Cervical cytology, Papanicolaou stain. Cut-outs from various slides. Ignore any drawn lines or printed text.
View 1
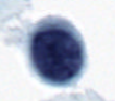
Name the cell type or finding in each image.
Seen here: high-grade squamous intraepithelial lesion (HSIL) (category: epithelial cell abnormality, squamous).
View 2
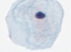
Read as intermediate squamous cell(s).
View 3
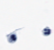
The finding here is neutrophil(s).
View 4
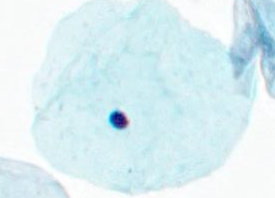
Seen here: superficial squamous cell(s) (category: normal cellular component).
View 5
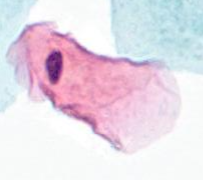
The finding here is superficial squamous cell(s).